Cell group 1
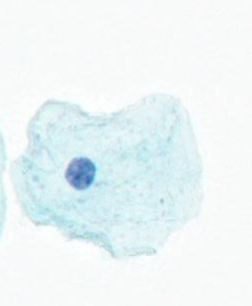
Cervical Pap test under the microscope.
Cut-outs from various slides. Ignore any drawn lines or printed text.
Finding: intermediate squamous cell(s)
Category: normal cellular component
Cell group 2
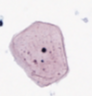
Finding: superficial squamous cell(s)
Category: normal cellular component